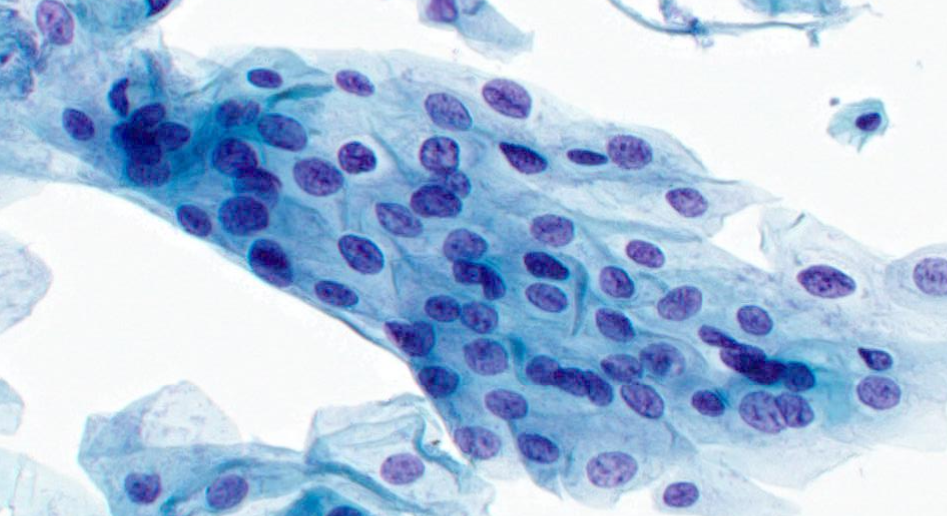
Cervical cytology, Papanicolaou stain.
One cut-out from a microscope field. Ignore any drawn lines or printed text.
{"finding": "squamous metaplasia", "category": "non-neoplastic finding"}